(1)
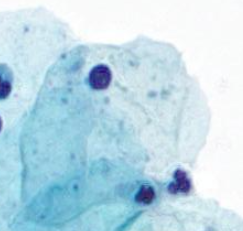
Gynecologic cytology (Pap test).
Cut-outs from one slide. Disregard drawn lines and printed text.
Seen here: superficial squamous cell(s) (category: normal cellular component).
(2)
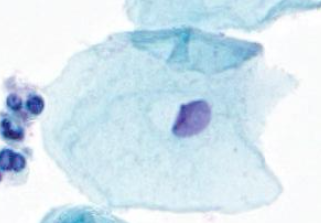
Interpretation: intermediate squamous cell(s).
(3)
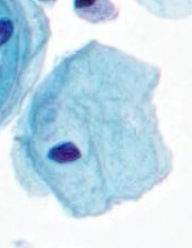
Superficial squamous cell(s). Category: normal cellular component.